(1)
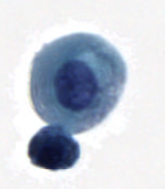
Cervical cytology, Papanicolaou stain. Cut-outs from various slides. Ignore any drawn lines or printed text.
Finding: parabasal cell(s)
Category: normal cellular component
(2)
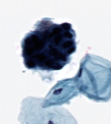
Finding: high-grade squamous intraepithelial lesion (HSIL)
Category: epithelial cell abnormality, squamous
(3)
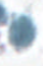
Finding: Trichomonas vaginalis
Category: organism
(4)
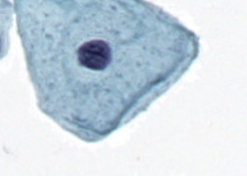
Finding: intermediate squamous cell(s)
Category: normal cellular component
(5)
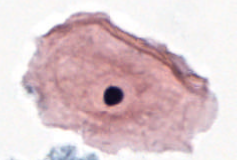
Finding: superficial squamous cell(s)
Category: normal cellular component